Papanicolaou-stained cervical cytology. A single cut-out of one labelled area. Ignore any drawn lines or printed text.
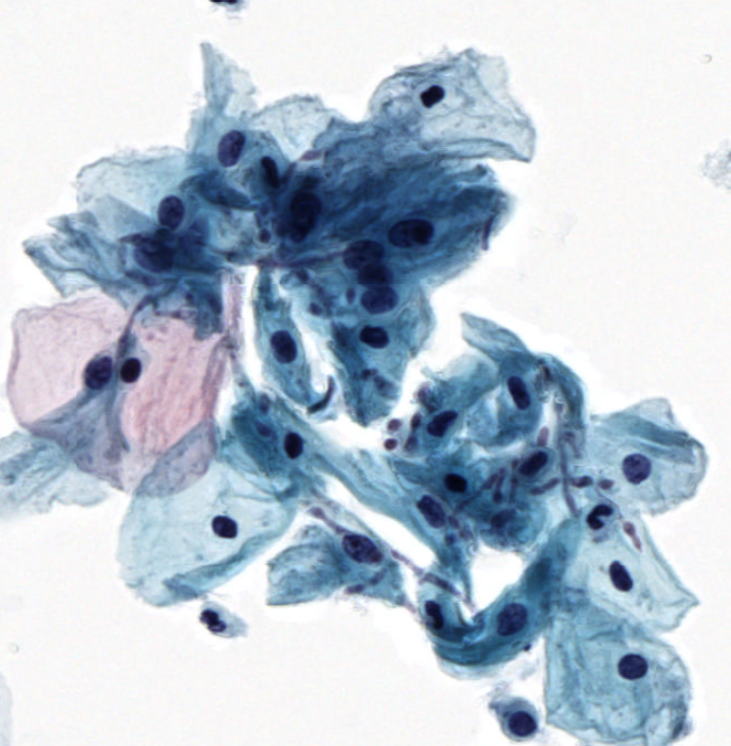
The finding here is fungal organisms morphologically consistent with Candida spp.